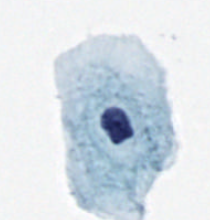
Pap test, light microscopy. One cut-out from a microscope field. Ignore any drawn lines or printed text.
Intermediate squamous cell(s).